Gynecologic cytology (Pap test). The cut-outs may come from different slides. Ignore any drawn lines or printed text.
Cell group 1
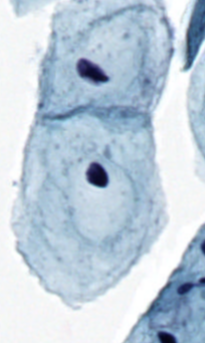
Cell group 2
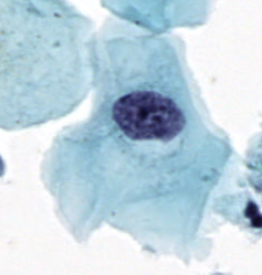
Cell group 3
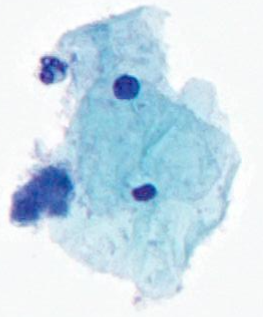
Cell group 1: superficial squamous cell(s)
Cell group 2: ASC-US
Cell group 3: intermediate squamous cell(s)